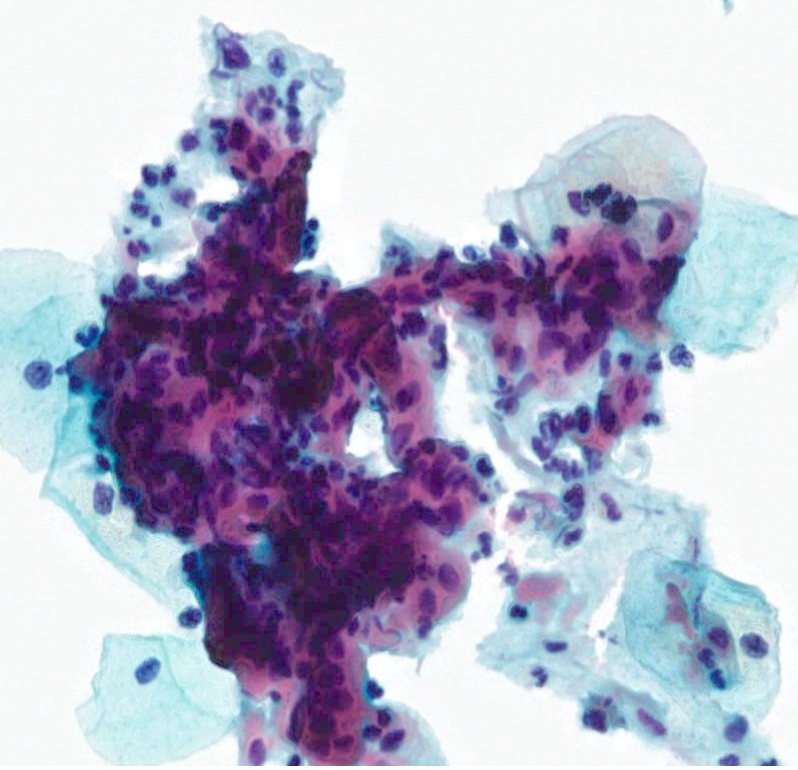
Cervical cytology, Papanicolaou stain.
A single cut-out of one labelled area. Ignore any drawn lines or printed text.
Finding: squamous metaplasia
Category: non-neoplastic finding